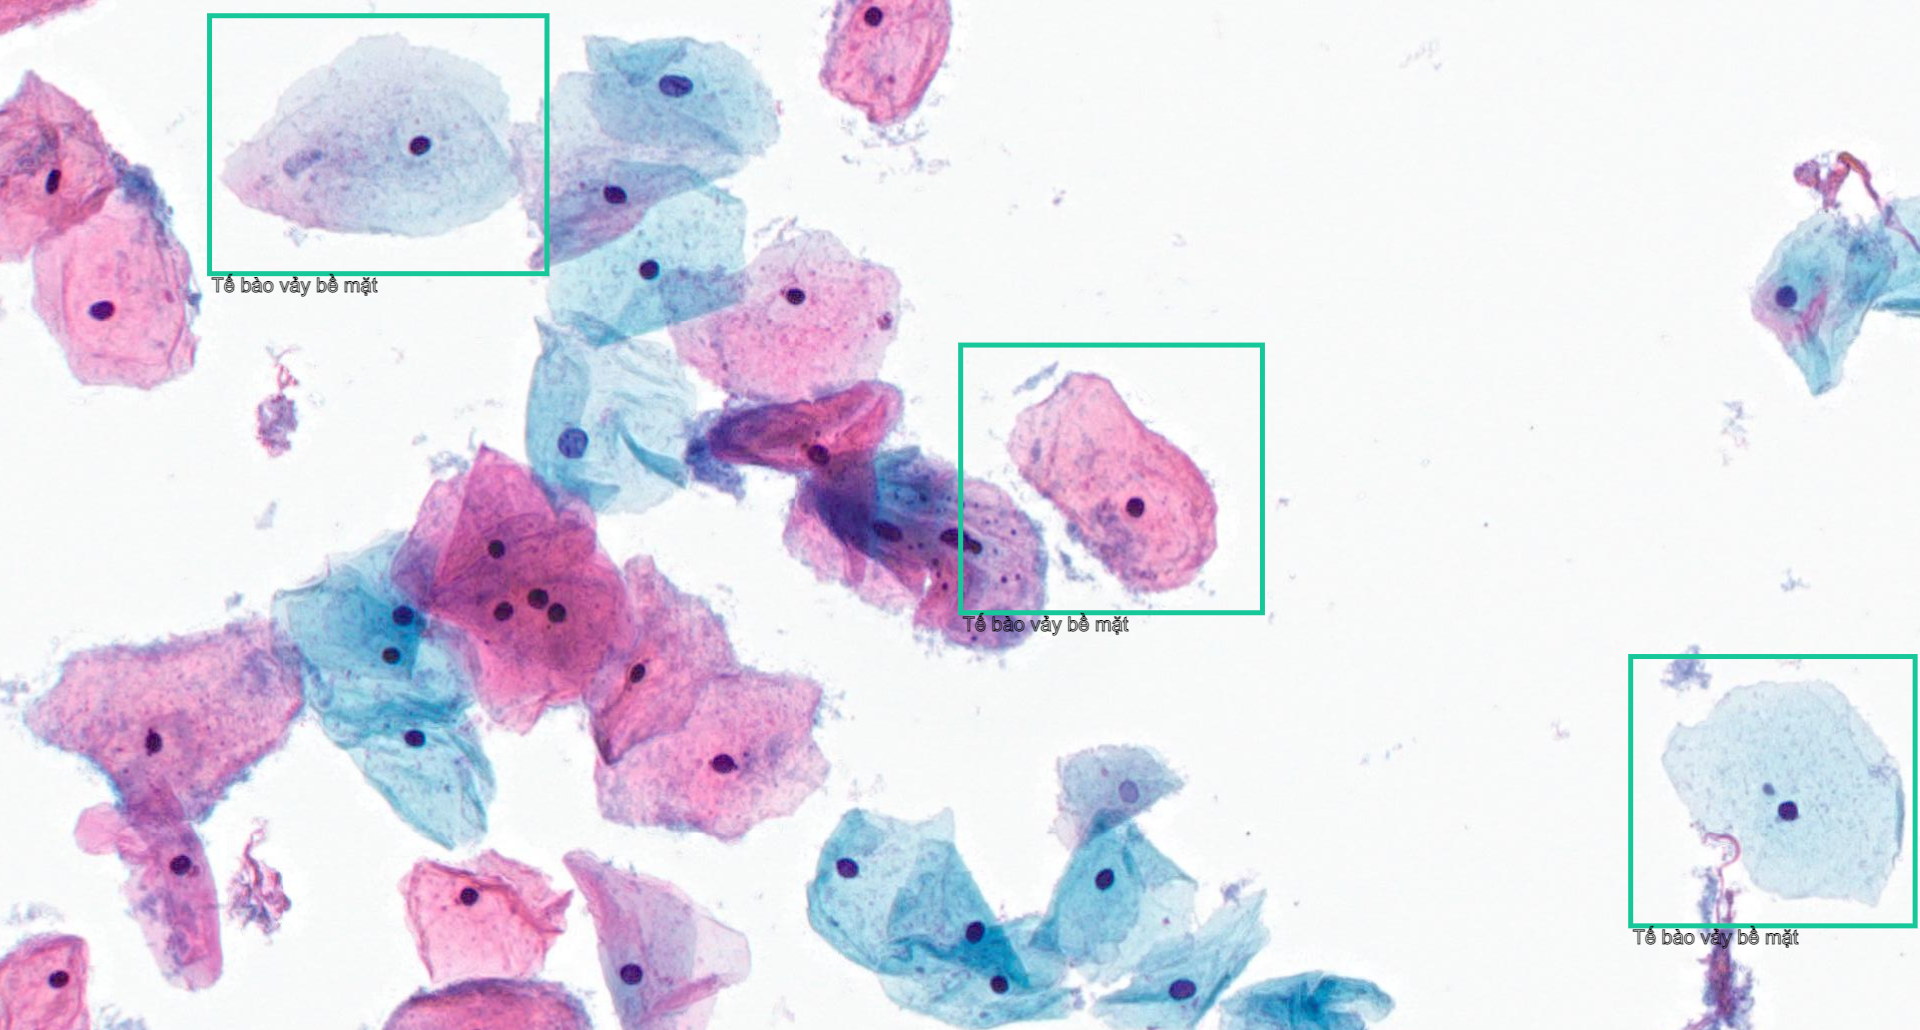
Gynecologic cytology (Pap test).
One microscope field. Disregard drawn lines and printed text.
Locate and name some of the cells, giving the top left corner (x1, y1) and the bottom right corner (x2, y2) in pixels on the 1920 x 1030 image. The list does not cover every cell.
Gardnerella vaginalis at x1=15, y1=601, x2=331, y2=851
Superficial squamous cell(s) at x1=210, y1=16, x2=547, y2=274
Gardnerella vaginalis at x1=596, y1=648, x2=842, y2=856
Superficial squamous cell(s) at x1=961, y1=345, x2=1262, y2=613
Superficial squamous cell(s) at x1=1631, y1=657, x2=1915, y2=926